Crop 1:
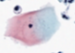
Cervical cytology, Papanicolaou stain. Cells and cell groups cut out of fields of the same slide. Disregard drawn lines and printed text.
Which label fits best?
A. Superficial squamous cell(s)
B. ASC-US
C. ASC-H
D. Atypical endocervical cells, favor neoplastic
A. Superficial squamous cell(s)
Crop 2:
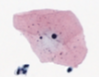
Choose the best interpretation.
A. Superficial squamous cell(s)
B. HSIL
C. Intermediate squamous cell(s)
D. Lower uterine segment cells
A. Superficial squamous cell(s)